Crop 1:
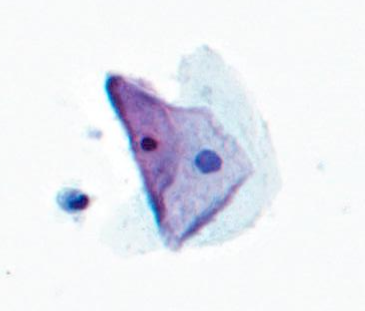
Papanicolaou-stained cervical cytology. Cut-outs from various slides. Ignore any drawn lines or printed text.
This shows superficial squamous cell(s).
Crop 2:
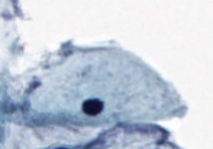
This shows intermediate squamous cell(s).
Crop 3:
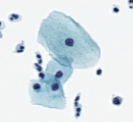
Interpretation: intermediate squamous cell(s).
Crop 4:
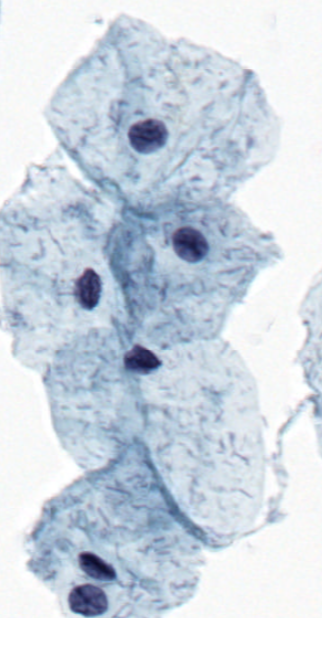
This shows intermediate squamous cell(s).
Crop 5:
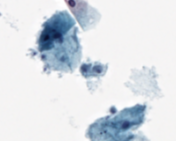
Interpretation: Trichomonas vaginalis.
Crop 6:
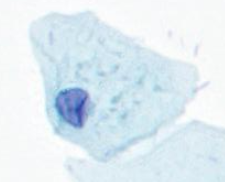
Seen here: intermediate squamous cell(s) (category: normal cellular component).